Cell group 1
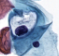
Gynecologic cytology (Pap test).
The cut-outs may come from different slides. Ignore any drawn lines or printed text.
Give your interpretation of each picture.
Read as LSIL.
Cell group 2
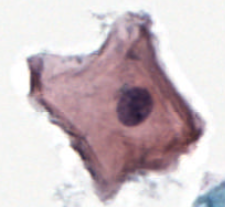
Interpretation: intermediate squamous cell(s).
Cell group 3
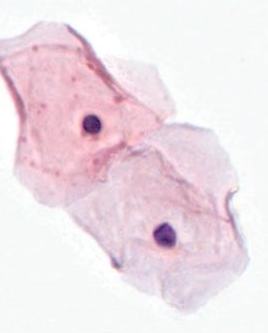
This shows superficial squamous cell(s).
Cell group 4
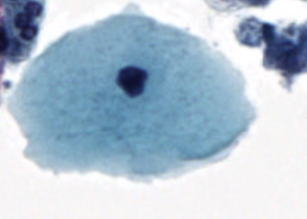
Seen here: superficial squamous cell(s) (category: normal cellular component).
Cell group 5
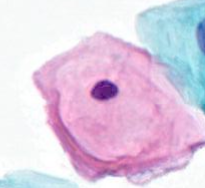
Interpretation: superficial squamous cell(s).